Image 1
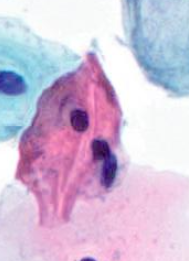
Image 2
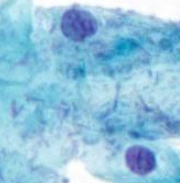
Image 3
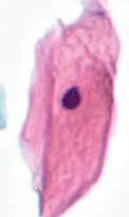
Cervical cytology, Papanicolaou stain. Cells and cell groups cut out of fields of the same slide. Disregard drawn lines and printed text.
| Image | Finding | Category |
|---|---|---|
| 1 | superficial squamous cell(s) | normal cellular component |
| 2 | Gardnerella vaginalis (shift in flora suggestive of bacterial vaginosis) | organism |
| 3 | superficial squamous cell(s) | normal cellular component |